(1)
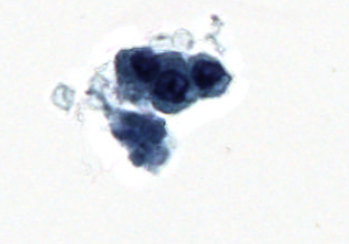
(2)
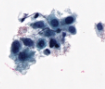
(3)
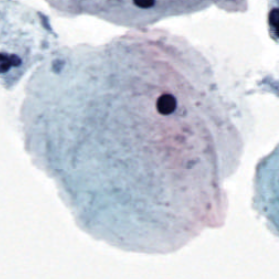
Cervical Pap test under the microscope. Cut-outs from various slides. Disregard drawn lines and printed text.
Image 1: squamous cell(s) with repair
Image 2: HSIL
Image 3: superficial squamous cell(s)